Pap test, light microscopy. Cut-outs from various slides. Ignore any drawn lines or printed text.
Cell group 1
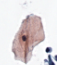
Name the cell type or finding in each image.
Seen here: superficial squamous cell(s) (category: normal cellular component).
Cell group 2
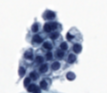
Endocervical cell(s). Category: normal cellular component.
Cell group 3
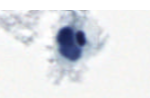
The finding here is neutrophil(s).